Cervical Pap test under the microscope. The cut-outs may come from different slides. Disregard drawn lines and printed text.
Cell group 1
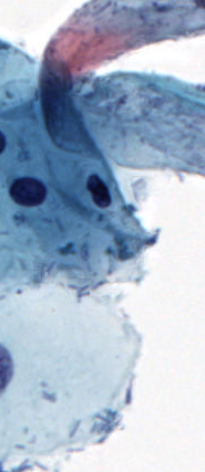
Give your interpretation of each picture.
The finding here is intermediate squamous cell(s).
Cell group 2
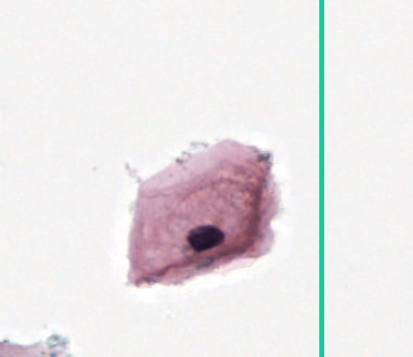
Superficial squamous cell(s).
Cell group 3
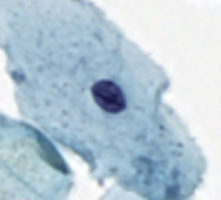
This shows intermediate squamous cell(s).
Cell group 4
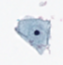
The finding here is intermediate squamous cell(s).
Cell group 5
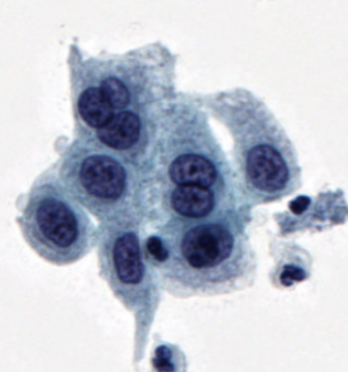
Read as ASC-H.
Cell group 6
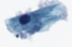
Intermediate squamous cell(s). Category: normal cellular component.